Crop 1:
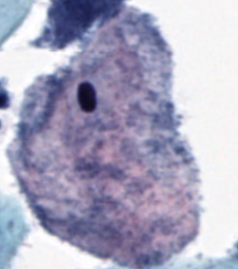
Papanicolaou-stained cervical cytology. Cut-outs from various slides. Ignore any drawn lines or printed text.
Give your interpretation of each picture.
Gardnerella vaginalis (shift in flora suggestive of bacterial vaginosis). Category: organism.
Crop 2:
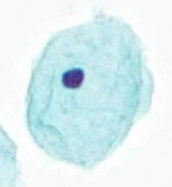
Read as superficial squamous cell(s).
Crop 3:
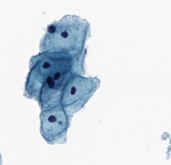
This shows intermediate squamous cell(s).
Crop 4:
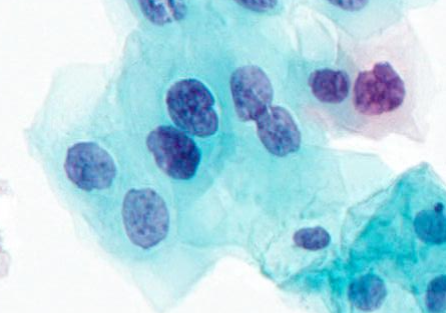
Seen here: low-grade squamous intraepithelial lesion (LSIL) (category: epithelial cell abnormality, squamous).
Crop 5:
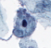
Gardnerella vaginalis (shift in flora suggestive of bacterial vaginosis).
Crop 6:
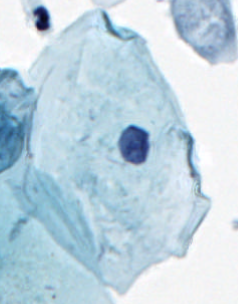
Superficial squamous cell(s).
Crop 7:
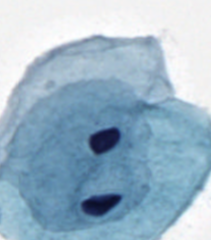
The finding here is intermediate squamous cell(s).
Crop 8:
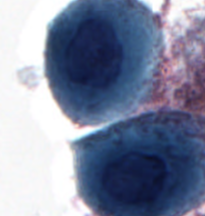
This shows squamous metaplasia.